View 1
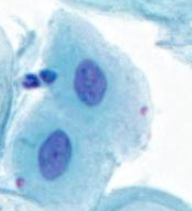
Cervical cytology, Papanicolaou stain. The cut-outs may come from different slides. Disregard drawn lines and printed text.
Squamous metaplasia.
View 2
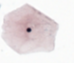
Interpretation: superficial squamous cell(s).
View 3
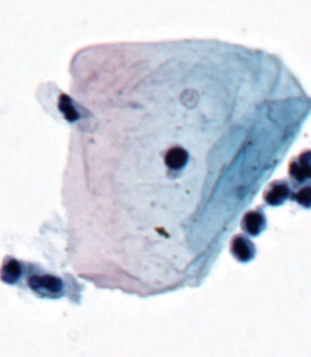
This shows superficial squamous cell(s).
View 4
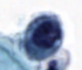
Seen here: squamous metaplasia (category: non-neoplastic finding).
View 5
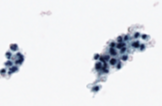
Read as polymorphonuclear neutrophil(s).